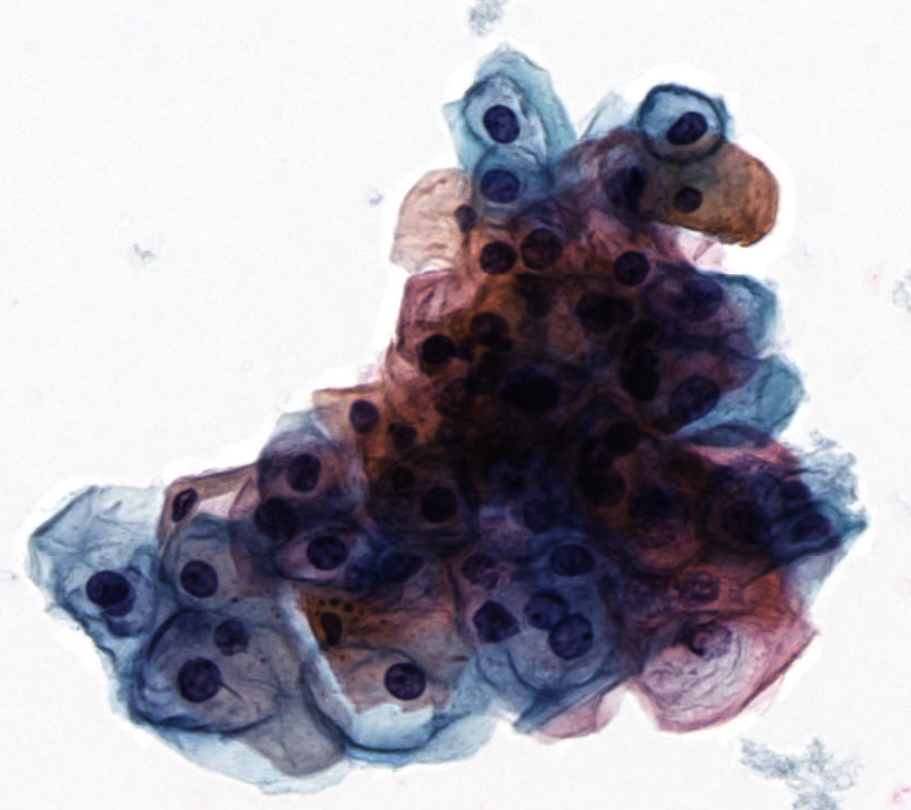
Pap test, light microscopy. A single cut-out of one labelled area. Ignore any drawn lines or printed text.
Seen here: LSIL (category: epithelial cell abnormality, squamous).